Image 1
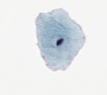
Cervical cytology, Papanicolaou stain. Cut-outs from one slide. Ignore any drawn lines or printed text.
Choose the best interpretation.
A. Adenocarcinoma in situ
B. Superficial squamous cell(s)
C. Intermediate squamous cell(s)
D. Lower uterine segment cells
C. Intermediate squamous cell(s)
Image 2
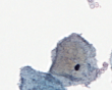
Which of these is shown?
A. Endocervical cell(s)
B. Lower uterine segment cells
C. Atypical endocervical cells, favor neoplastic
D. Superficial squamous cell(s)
D. Superficial squamous cell(s)
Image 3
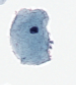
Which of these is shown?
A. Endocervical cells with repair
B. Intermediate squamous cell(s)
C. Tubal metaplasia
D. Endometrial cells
B. Intermediate squamous cell(s)